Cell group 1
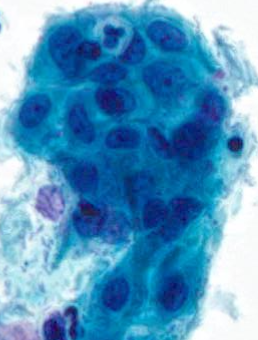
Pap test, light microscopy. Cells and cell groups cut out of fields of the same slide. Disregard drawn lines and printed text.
Finding: intermediate squamous cell(s)
Category: normal cellular component
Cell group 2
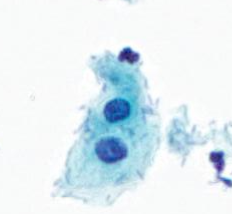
Finding: ASC-US
Category: epithelial cell abnormality, squamous
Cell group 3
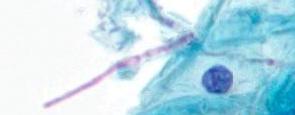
Finding: Candida spp.
Category: organism
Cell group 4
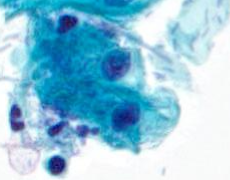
Finding: squamous metaplasia
Category: non-neoplastic finding
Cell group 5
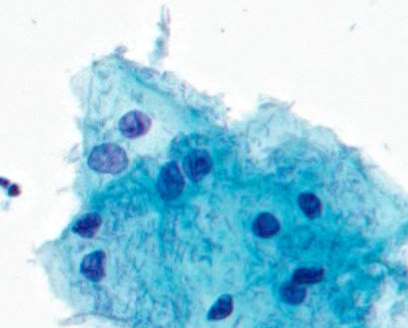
Finding: intermediate squamous cell(s)
Category: normal cellular component
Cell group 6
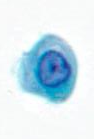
Finding: squamous metaplasia
Category: non-neoplastic finding
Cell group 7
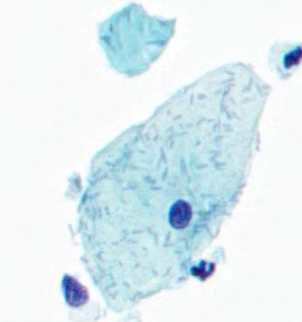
Finding: superficial squamous cell(s)
Category: normal cellular component
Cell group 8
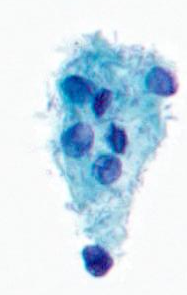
Finding: ASC-US
Category: epithelial cell abnormality, squamous